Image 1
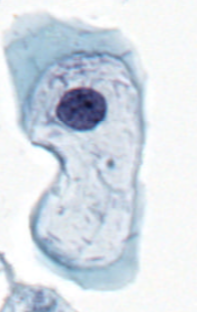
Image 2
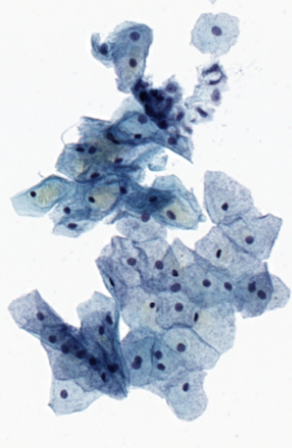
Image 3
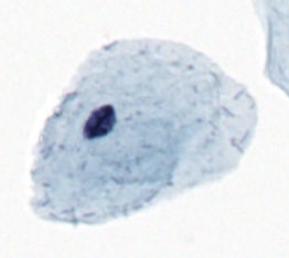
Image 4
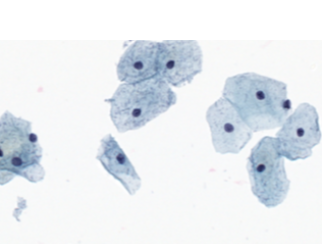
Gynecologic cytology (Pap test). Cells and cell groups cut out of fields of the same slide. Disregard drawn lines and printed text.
Image 1: ASC-US
Image 2: intermediate squamous cell(s)
Image 3: intermediate squamous cell(s)
Image 4: intermediate squamous cell(s)